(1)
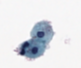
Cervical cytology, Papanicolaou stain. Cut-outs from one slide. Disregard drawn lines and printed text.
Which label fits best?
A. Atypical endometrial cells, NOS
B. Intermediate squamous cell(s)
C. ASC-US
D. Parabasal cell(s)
D. Parabasal cell(s)
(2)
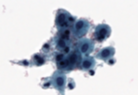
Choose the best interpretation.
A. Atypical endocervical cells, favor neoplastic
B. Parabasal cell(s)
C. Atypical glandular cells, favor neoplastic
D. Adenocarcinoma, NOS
B. Parabasal cell(s)
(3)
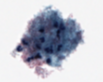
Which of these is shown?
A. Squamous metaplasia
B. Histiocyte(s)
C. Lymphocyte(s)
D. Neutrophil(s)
D. Neutrophil(s)